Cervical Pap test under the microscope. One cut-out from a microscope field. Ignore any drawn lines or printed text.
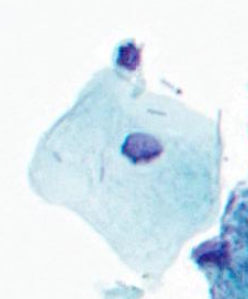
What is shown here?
Superficial squamous cell(s).